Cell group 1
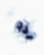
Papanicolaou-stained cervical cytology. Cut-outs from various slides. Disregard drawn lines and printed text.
Neutrophil(s).
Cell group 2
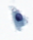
Interpretation: squamous metaplasia.
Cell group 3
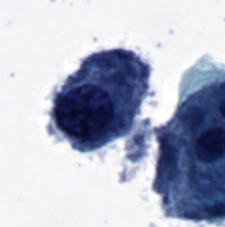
Atypical squamous cells, cannot exclude HSIL (ASC-H). Category: epithelial cell abnormality, squamous.
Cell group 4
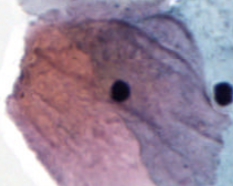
Seen here: superficial squamous cell(s) (category: normal cellular component).
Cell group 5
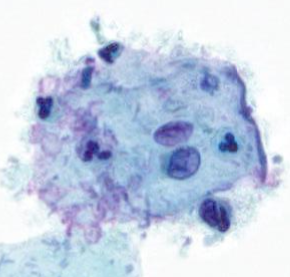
Gardnerella vaginalis (shift in flora suggestive of bacterial vaginosis).
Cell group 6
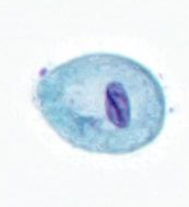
This shows squamous metaplasia.
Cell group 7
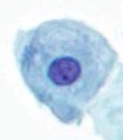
Read as parabasal cell(s).
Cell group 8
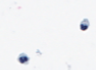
Neutrophil(s).